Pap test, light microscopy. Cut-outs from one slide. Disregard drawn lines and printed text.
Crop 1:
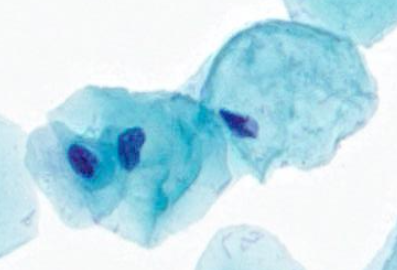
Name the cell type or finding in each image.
Superficial squamous cell(s).
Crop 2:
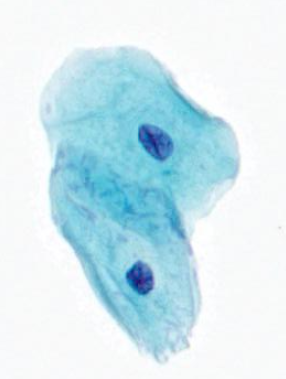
Intermediate squamous cell(s). Category: normal cellular component.
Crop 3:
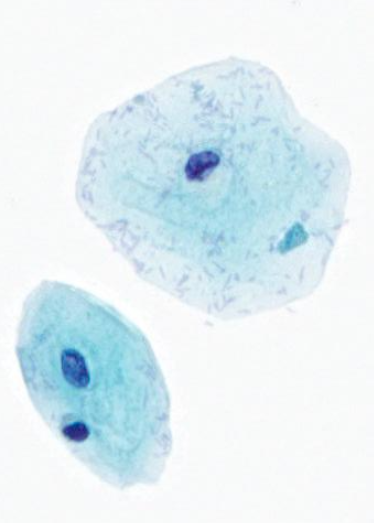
Intermediate squamous cell(s).
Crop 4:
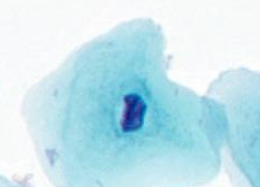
Read as superficial squamous cell(s).
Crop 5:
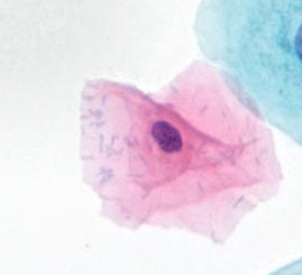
Interpretation: superficial squamous cell(s).